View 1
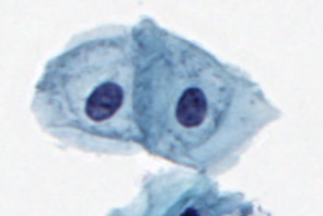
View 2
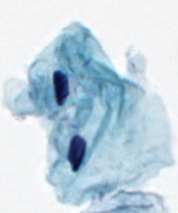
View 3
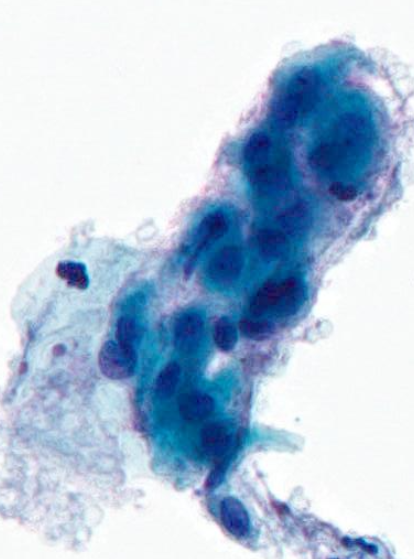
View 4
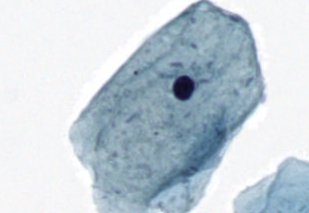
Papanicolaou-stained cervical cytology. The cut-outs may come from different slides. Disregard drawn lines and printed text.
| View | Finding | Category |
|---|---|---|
| 1 | intermediate squamous cell(s) | normal cellular component |
| 2 | intermediate squamous cell(s) | normal cellular component |
| 3 | squamous metaplasia | non-neoplastic finding |
| 4 | superficial squamous cell(s) | normal cellular component |